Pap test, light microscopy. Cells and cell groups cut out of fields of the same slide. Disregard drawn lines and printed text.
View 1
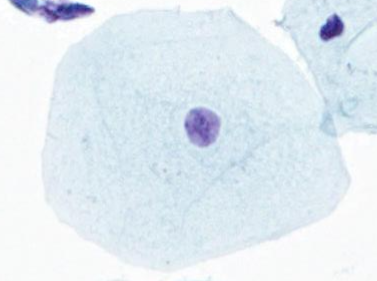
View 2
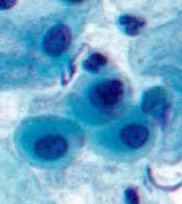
{"view_1": "intermediate squamous cell(s)", "view_2": "squamous metaplasia"}